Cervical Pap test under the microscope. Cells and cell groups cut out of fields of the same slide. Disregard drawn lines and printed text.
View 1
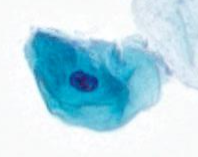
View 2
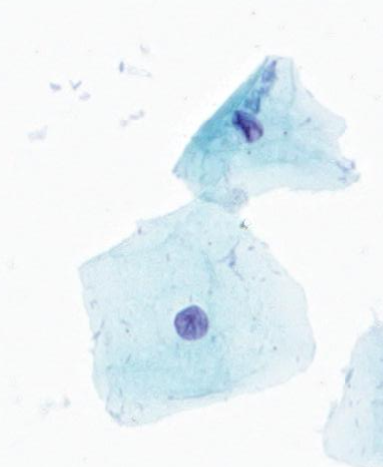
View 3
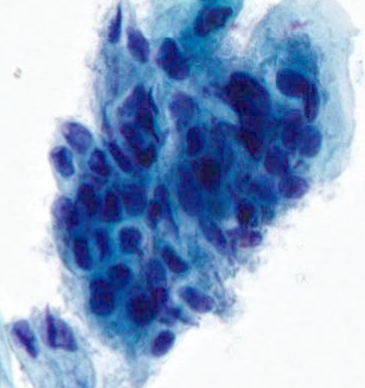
{"view_1": "intermediate squamous cell(s)", "view_2": "intermediate squamous cell(s)", "view_3": "endocervical cells with repair"}